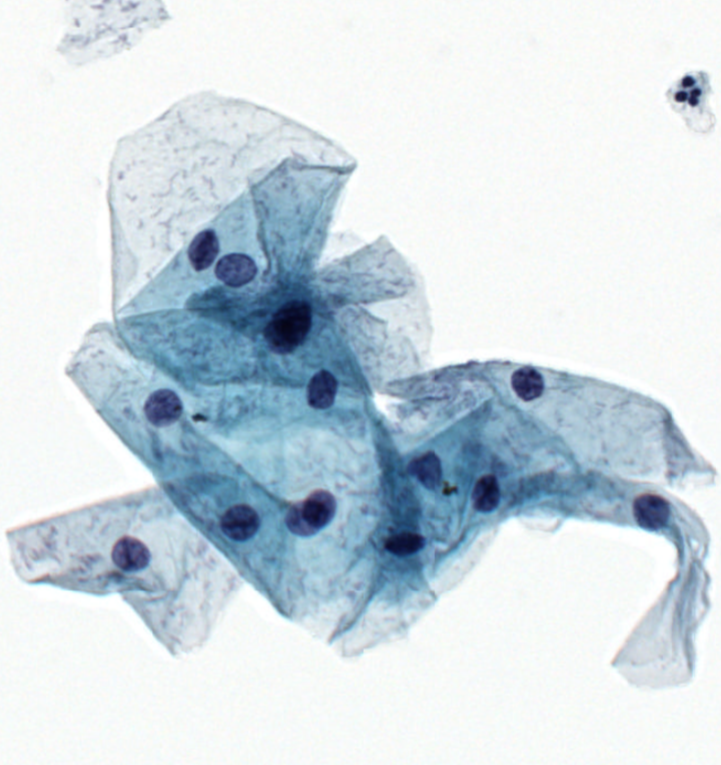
Cervical Pap test under the microscope.
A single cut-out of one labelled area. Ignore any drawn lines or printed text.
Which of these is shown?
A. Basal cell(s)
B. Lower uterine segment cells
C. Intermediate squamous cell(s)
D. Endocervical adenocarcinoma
C. Intermediate squamous cell(s)